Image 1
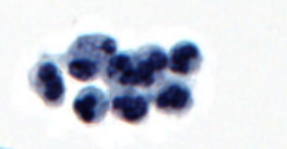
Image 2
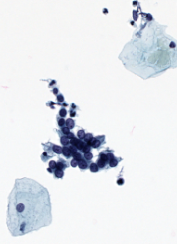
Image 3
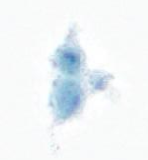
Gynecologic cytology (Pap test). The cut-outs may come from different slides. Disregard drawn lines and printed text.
Image 1: polymorphonuclear neutrophil(s)
Image 2: ASC-H
Image 3: Trichomonas vaginalis